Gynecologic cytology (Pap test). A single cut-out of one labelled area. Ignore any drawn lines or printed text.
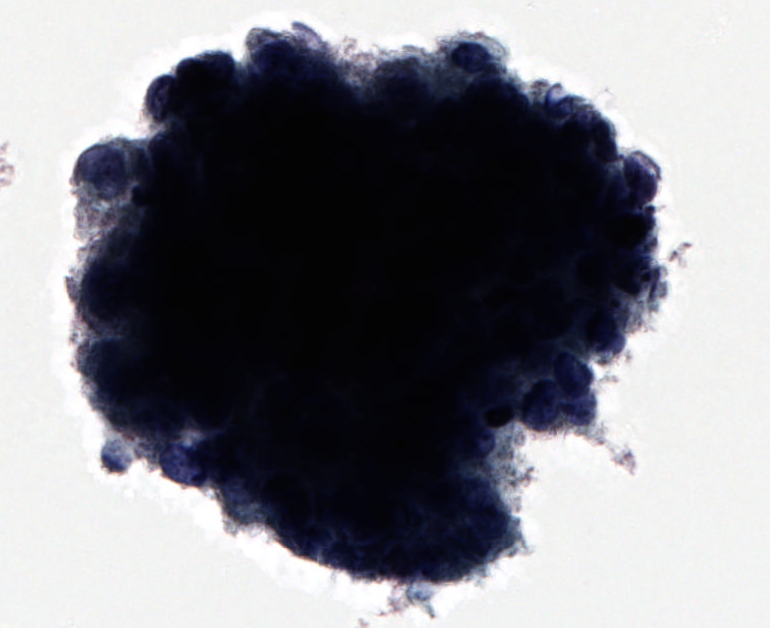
Finding: high-grade squamous intraepithelial lesion (HSIL)
Category: epithelial cell abnormality, squamous